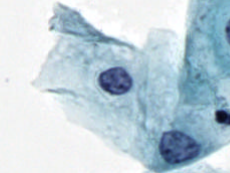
Gynecologic cytology (Pap test).
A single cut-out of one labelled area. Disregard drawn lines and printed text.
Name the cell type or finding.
Read as intermediate squamous cell(s).